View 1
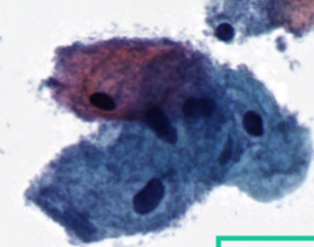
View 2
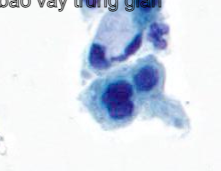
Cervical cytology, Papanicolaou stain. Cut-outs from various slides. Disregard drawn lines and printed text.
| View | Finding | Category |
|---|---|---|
| 1 | intermediate squamous cell(s) | normal cellular component |
| 2 | endocervical cell(s) | normal cellular component |